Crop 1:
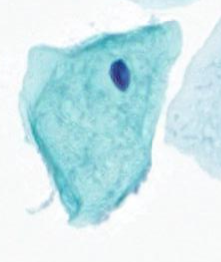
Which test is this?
Papanicolaou-stained cervical cytology.
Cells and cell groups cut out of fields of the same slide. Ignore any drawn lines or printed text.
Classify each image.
The finding here is superficial squamous cell(s).
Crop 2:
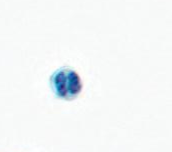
The finding here is neutrophil(s).
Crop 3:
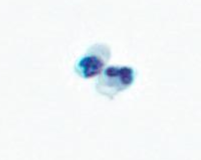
Neutrophil(s).
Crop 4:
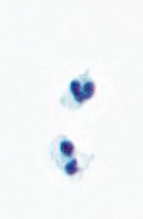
The finding here is neutrophil(s).
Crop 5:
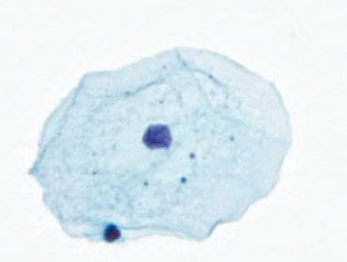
Superficial squamous cell(s).
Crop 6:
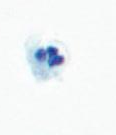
The finding here is neutrophil(s).